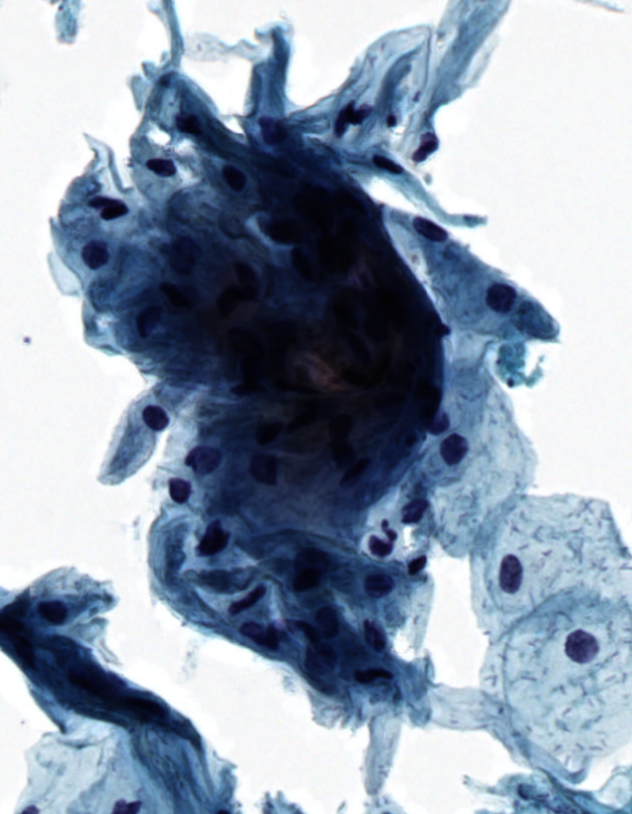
Cervical Pap test under the microscope.
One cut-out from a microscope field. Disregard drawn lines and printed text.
Finding: squamous cell(s) with repair
Category: non-neoplastic finding